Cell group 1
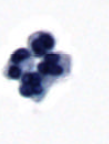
Papanicolaou-stained cervical cytology.
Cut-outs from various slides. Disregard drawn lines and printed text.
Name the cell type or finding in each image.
This shows polymorphonuclear neutrophil(s).
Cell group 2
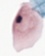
This shows superficial squamous cell(s).
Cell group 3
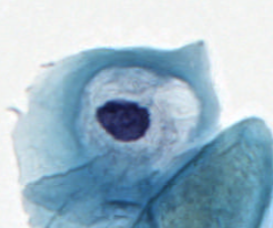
LSIL. Category: epithelial cell abnormality, squamous.
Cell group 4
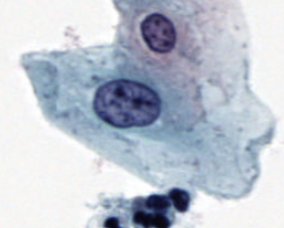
Squamous cell(s) with repair.